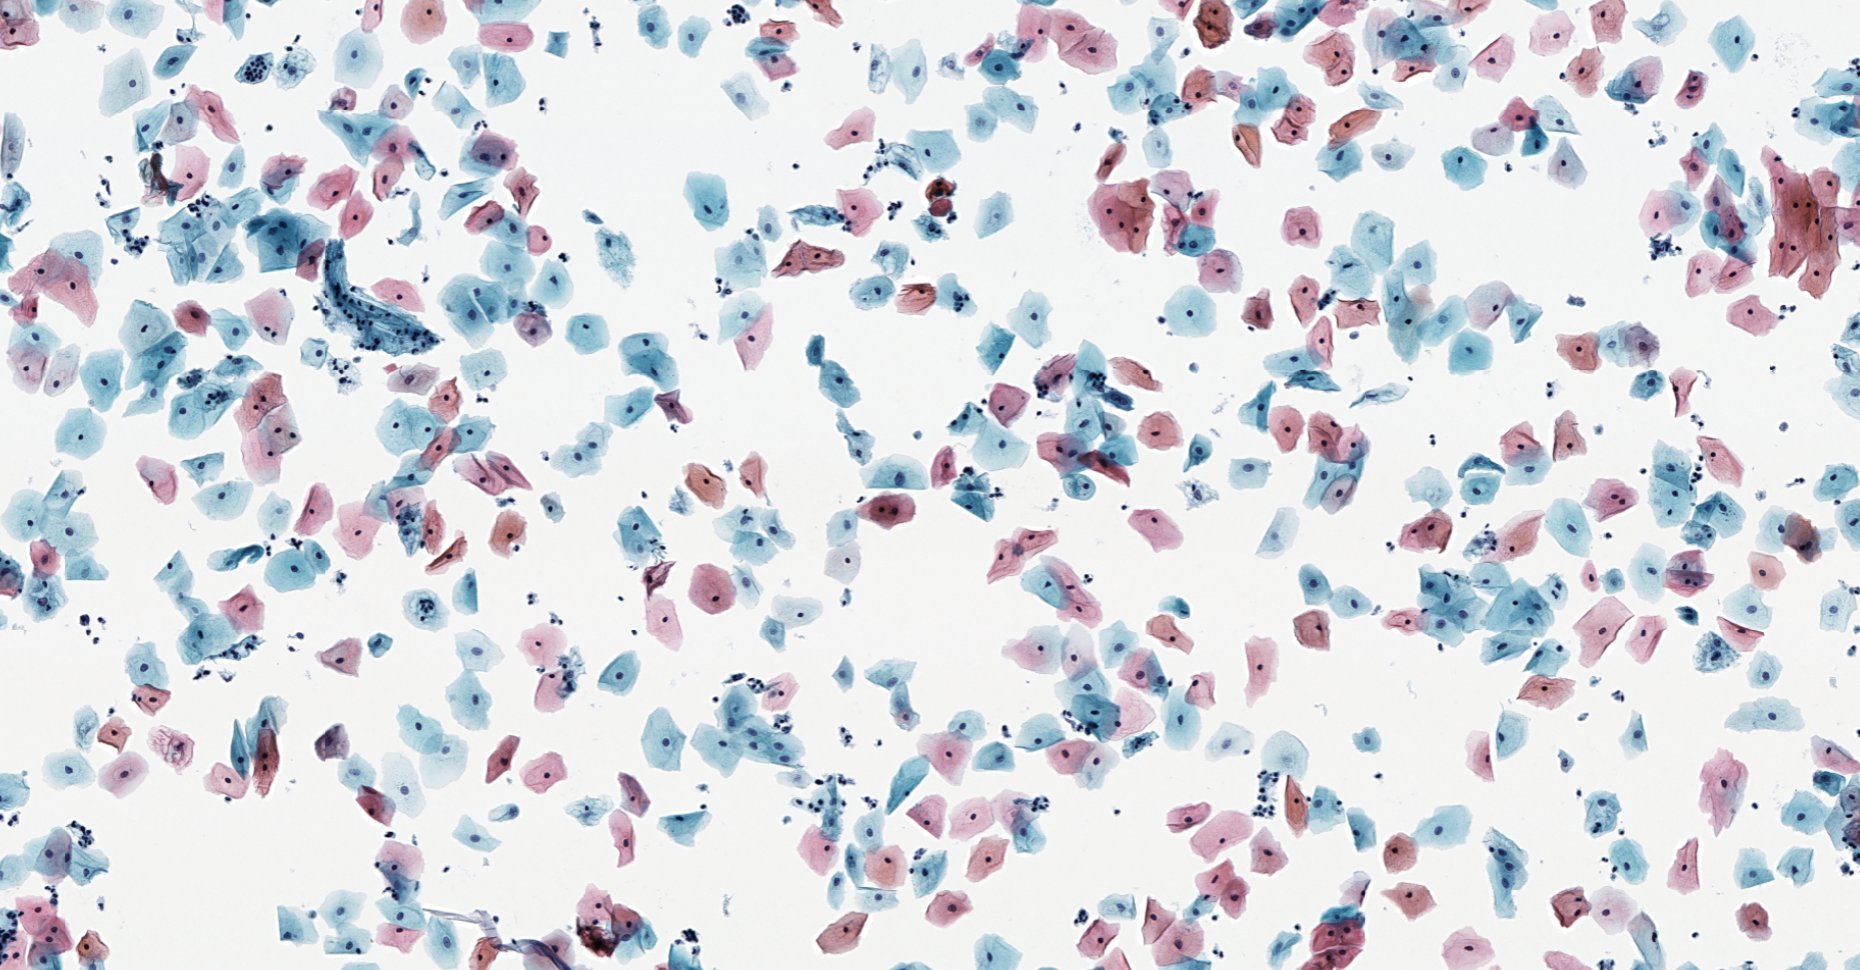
Cervical cytology, Papanicolaou stain.
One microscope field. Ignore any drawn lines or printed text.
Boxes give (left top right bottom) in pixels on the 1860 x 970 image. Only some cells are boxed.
- (787 378 1052 590): intermediate squamous cell(s)